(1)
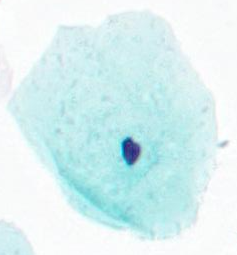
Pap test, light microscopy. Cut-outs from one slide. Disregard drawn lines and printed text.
Seen here: superficial squamous cell(s) (category: normal cellular component).
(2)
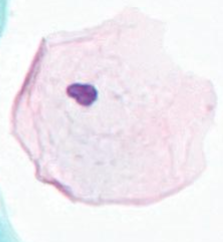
Seen here: superficial squamous cell(s) (category: normal cellular component).
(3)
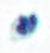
Neutrophil(s).
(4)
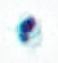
Read as neutrophil(s).